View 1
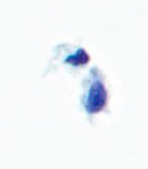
Cervical Pap test under the microscope.
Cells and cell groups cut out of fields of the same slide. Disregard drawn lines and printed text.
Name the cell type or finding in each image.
Interpretation: histiocyte(s).
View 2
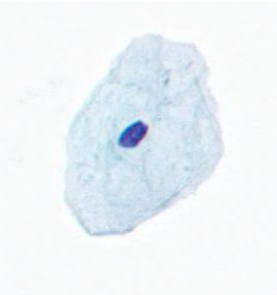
Seen here: intermediate squamous cell(s) (category: normal cellular component).
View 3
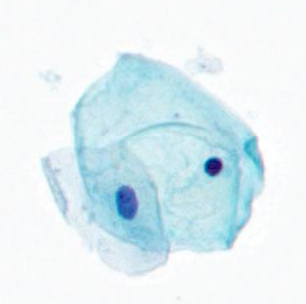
Superficial squamous cell(s).
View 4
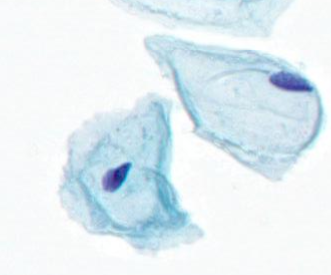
The finding here is superficial squamous cell(s).